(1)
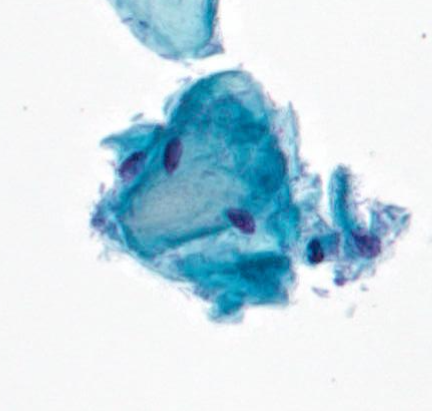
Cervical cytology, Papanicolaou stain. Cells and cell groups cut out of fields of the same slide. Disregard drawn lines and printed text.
Finding: intermediate squamous cell(s)
Category: normal cellular component
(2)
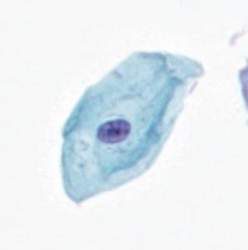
Finding: intermediate squamous cell(s)
Category: normal cellular component